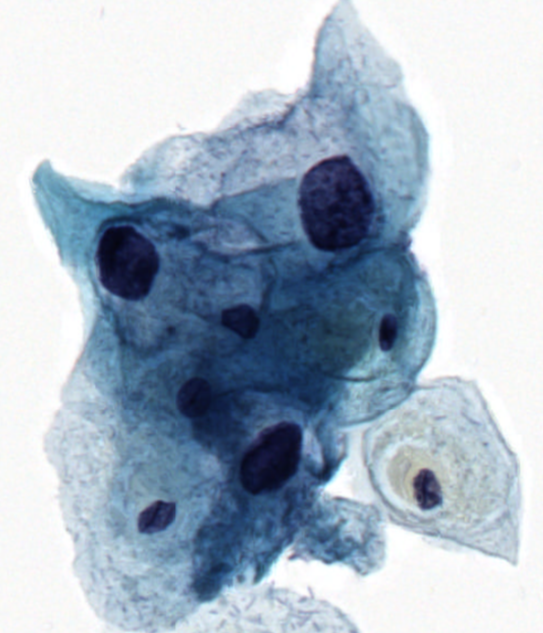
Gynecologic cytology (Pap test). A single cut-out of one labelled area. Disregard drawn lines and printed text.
LSIL.